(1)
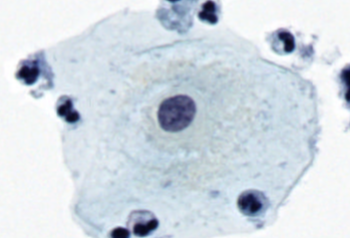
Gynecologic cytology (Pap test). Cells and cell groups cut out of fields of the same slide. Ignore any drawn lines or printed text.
Finding: intermediate squamous cell(s)
Category: normal cellular component
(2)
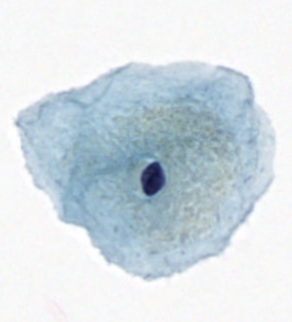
Finding: intermediate squamous cell(s)
Category: normal cellular component